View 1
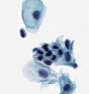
Cervical cytology, Papanicolaou stain.
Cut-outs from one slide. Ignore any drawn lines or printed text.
Read as polymorphonuclear neutrophil(s).
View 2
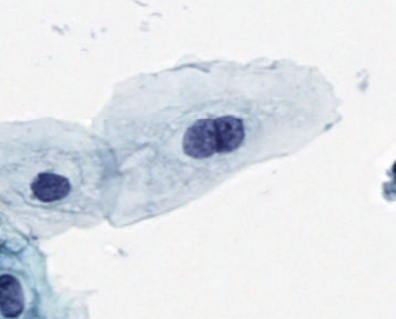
Intermediate squamous cell(s). Category: normal cellular component.
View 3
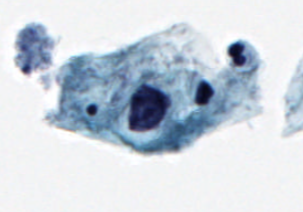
This shows ASC-US.
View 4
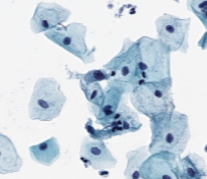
Intermediate squamous cell(s). Category: normal cellular component.
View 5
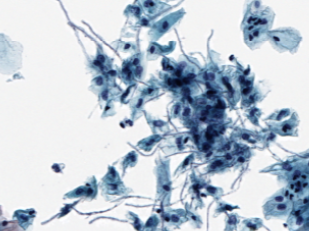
This shows fungal organisms morphologically consistent with Candida spp.